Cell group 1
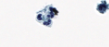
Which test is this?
Cervical Pap test under the microscope.
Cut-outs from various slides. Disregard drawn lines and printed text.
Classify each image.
Interpretation: neutrophil(s).
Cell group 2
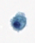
Parabasal cell(s). Category: normal cellular component.
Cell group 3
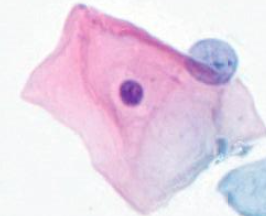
The finding here is superficial squamous cell(s).
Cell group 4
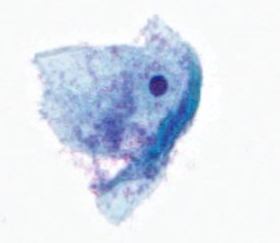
Seen here: Gardnerella vaginalis (shift in flora suggestive of bacterial vaginosis) (category: organism).